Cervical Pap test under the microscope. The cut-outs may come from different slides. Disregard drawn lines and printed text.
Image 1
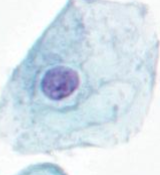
Intermediate squamous cell(s).
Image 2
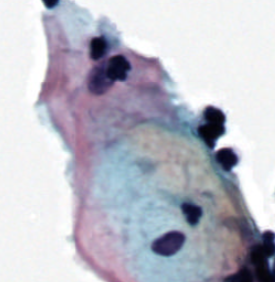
Seen here: superficial squamous cell(s) (category: normal cellular component).
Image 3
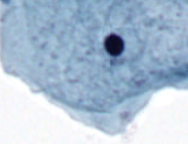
The finding here is superficial squamous cell(s).
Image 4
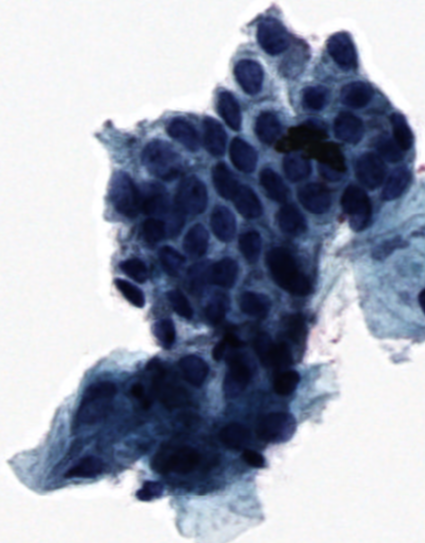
Seen here: endocervical glandular cell(s) (category: normal cellular component).
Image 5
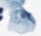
Interpretation: squamous cell(s) with a perinuclear halo.
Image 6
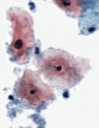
Interpretation: Gardnerella vaginalis.